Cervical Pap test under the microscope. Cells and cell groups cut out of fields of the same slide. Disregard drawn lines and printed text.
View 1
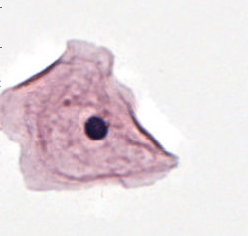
Read as superficial squamous cell(s).
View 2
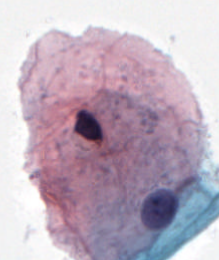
Superficial squamous cell(s).
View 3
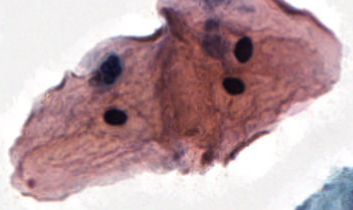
This shows superficial squamous cell(s).
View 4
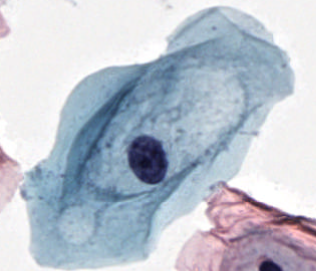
Read as intermediate squamous cell(s).
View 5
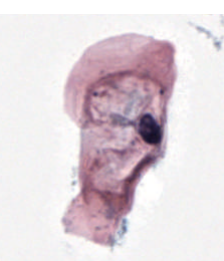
Seen here: LSIL (category: epithelial cell abnormality, squamous).
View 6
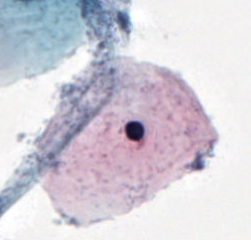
Superficial squamous cell(s). Category: normal cellular component.